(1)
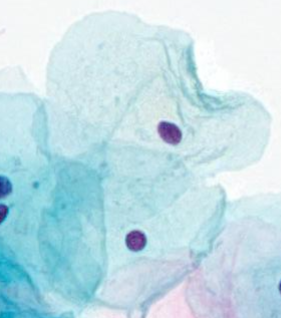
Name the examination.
Papanicolaou-stained cervical cytology.
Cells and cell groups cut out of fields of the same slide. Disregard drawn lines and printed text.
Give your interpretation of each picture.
The finding here is superficial squamous cell(s).
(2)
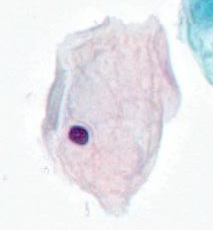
Superficial squamous cell(s).
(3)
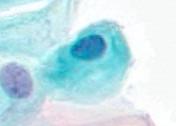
The finding here is squamous metaplasia.
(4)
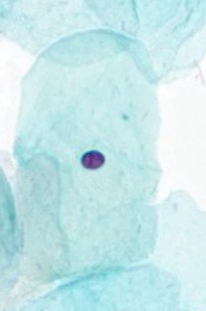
Read as superficial squamous cell(s).
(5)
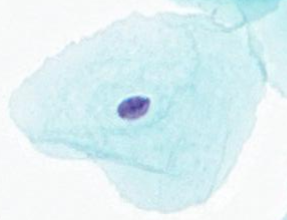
Interpretation: intermediate squamous cell(s).
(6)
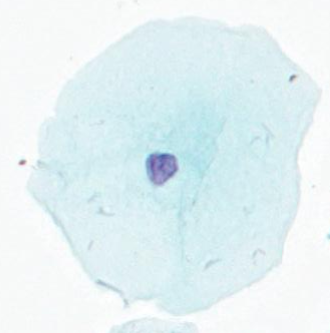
The finding here is intermediate squamous cell(s).